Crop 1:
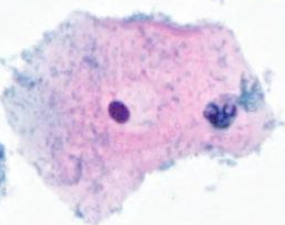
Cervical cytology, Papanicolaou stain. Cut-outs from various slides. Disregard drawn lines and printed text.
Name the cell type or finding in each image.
Interpretation: Gardnerella vaginalis (shift in flora suggestive of bacterial vaginosis).
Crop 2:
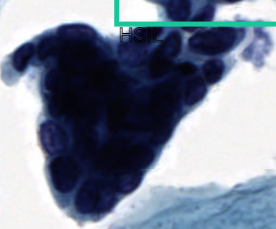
Interpretation: HSIL.
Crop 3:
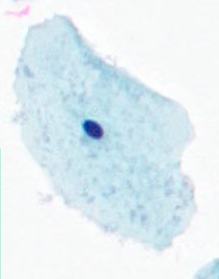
This shows superficial squamous cell(s).
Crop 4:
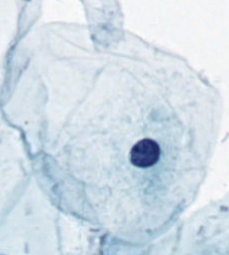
Seen here: superficial squamous cell(s) (category: normal cellular component).